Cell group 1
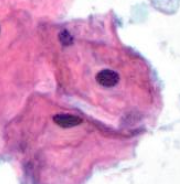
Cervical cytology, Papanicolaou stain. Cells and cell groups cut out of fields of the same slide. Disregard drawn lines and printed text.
Seen here: superficial squamous cell(s) (category: normal cellular component).
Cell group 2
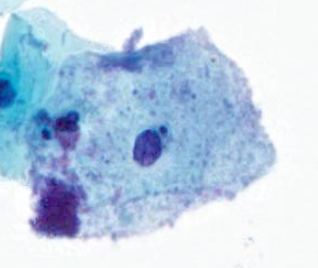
Seen here: Gardnerella vaginalis (category: organism).
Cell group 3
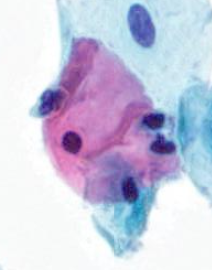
Interpretation: superficial squamous cell(s).
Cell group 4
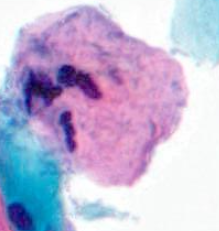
The finding here is superficial squamous cell(s).
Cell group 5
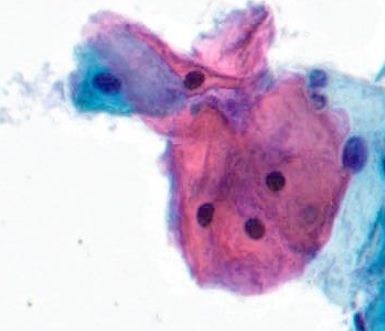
Superficial squamous cell(s). Category: normal cellular component.